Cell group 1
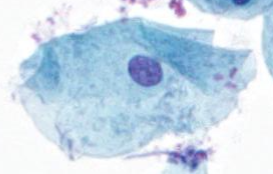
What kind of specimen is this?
Papanicolaou-stained cervical cytology.
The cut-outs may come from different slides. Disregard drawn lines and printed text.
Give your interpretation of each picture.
Seen here: intermediate squamous cell(s) (category: normal cellular component).
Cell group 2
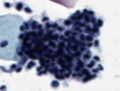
The finding here is endocervical cell(s).
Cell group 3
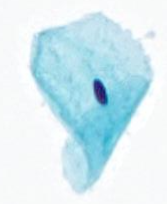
The finding here is superficial squamous cell(s).
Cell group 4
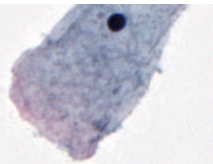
This shows superficial squamous cell(s).
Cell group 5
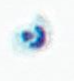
Polymorphonuclear neutrophil(s).
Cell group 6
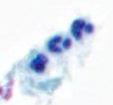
This shows polymorphonuclear neutrophil(s).